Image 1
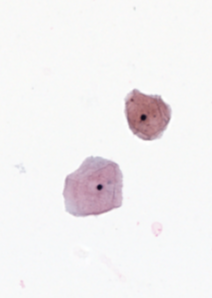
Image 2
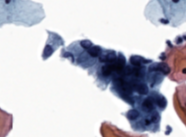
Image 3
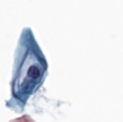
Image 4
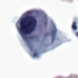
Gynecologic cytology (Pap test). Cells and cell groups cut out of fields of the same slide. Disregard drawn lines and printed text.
Image 1: superficial squamous cell(s)
Image 2: endocervical cell(s)
Image 3: LSIL
Image 4: LSIL